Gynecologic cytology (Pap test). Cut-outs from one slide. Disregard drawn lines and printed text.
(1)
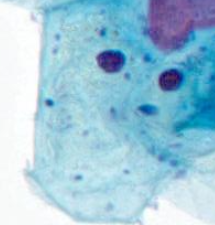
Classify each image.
This shows superficial squamous cell(s).
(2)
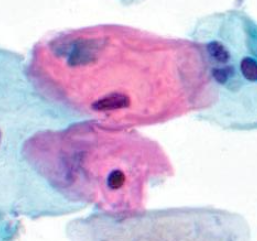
Seen here: superficial squamous cell(s) (category: normal cellular component).
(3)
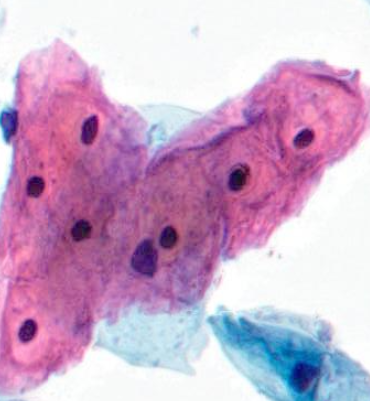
Seen here: superficial squamous cell(s) (category: normal cellular component).
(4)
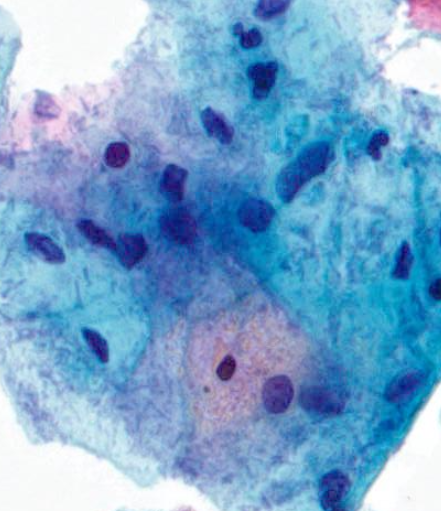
Seen here: Gardnerella vaginalis (category: organism).
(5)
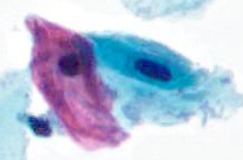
Read as superficial squamous cell(s).